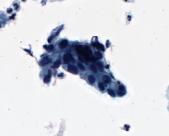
Pap test, light microscopy.
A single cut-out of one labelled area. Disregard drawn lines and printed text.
Endocervical glandular cell(s).